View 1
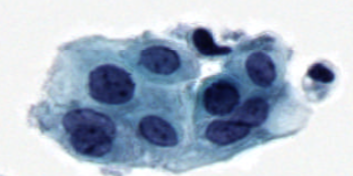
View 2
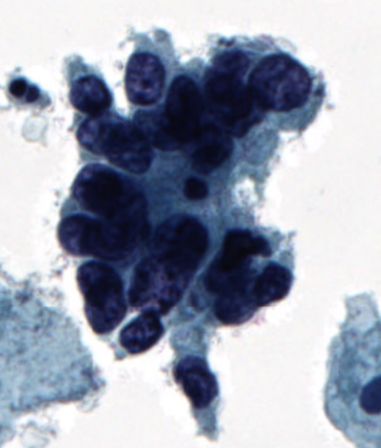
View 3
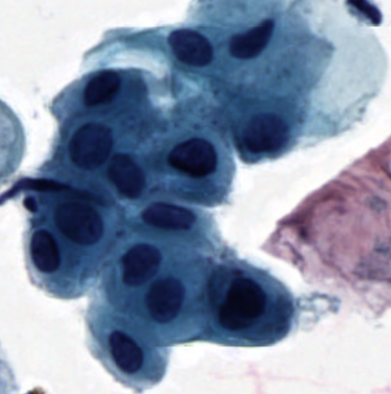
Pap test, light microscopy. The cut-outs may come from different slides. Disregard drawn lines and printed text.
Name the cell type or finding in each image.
View 1: high-grade squamous intraepithelial lesion (HSIL)
View 2: adenocarcinoma in situ (AIS)
View 3: squamous metaplasia